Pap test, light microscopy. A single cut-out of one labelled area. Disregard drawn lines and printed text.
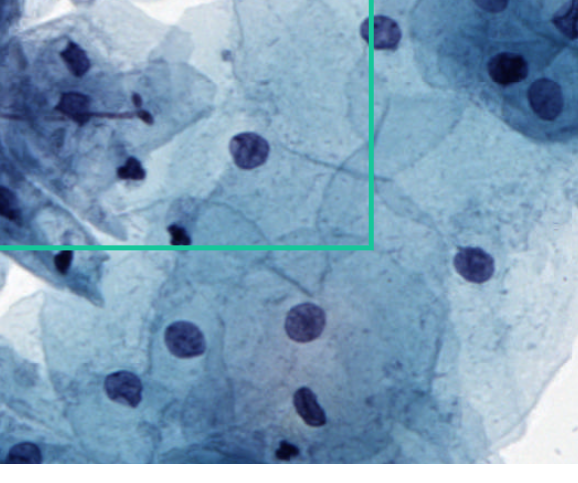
Finding: intermediate squamous cell(s)
Category: normal cellular component